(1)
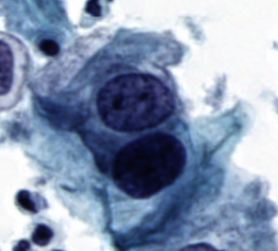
Cervical Pap test under the microscope.
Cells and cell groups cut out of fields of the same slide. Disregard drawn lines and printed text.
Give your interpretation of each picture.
HSIL. Category: epithelial cell abnormality, squamous.
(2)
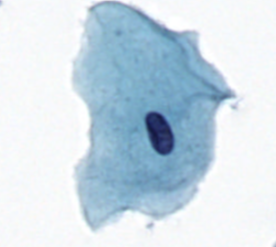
Read as intermediate squamous cell(s).